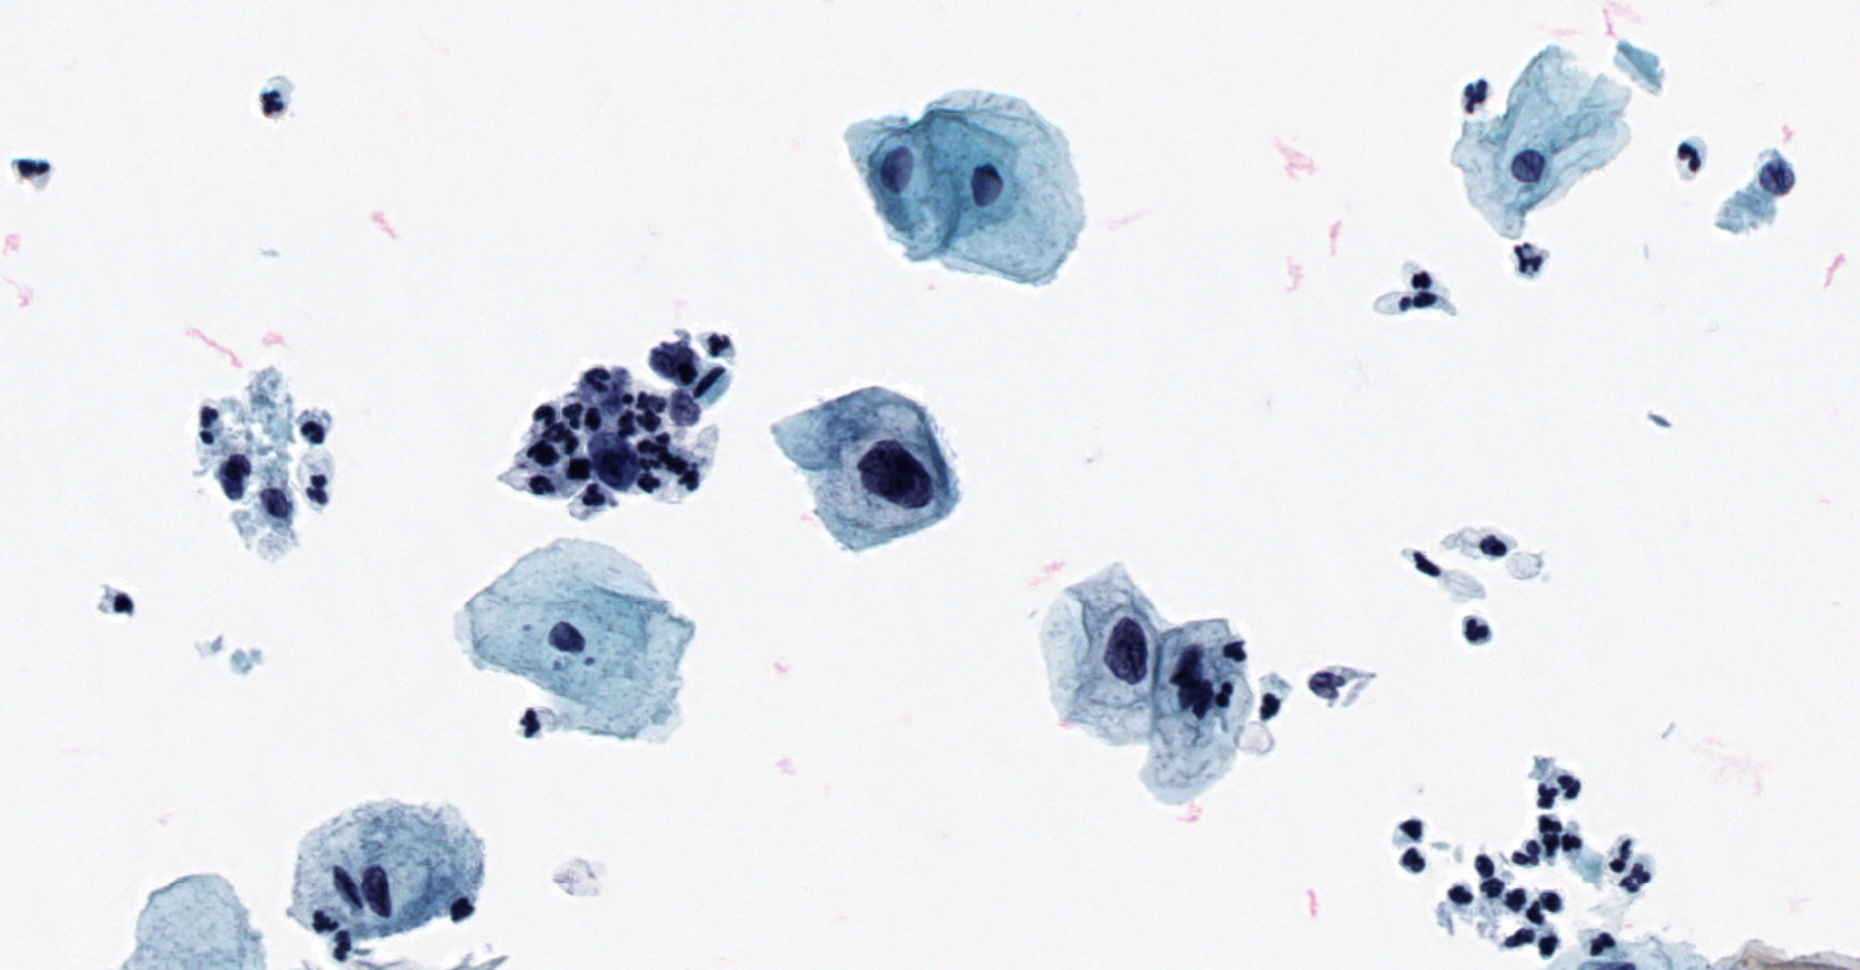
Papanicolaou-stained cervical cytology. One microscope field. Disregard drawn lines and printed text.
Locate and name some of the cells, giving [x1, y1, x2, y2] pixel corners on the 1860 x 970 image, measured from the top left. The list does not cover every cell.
- [387, 508, 776, 823]: intermediate squamous cell(s)
- [743, 337, 999, 580]: ASC-H
- [760, 60, 1174, 313]: intermediate squamous cell(s)
- [1045, 523, 1316, 812]: ASC-H
- [1364, 0, 1716, 289]: intermediate squamous cell(s)